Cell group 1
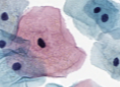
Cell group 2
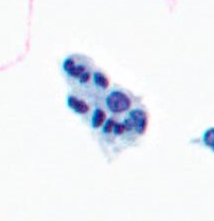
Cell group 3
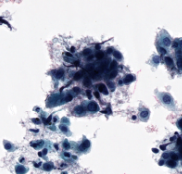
Papanicolaou-stained cervical cytology.
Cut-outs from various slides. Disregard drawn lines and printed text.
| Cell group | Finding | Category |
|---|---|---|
| 1 | superficial squamous cell(s) | normal cellular component |
| 2 | polymorphonuclear neutrophil(s) | - |
| 3 | ASC-H | epithelial cell abnormality, squamous |